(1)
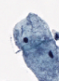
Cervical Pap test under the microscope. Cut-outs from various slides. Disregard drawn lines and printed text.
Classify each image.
Read as intermediate squamous cell(s).
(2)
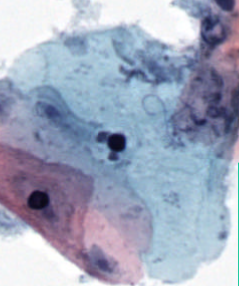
The finding here is intermediate squamous cell(s).